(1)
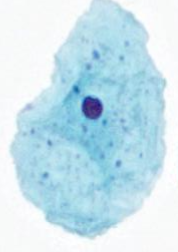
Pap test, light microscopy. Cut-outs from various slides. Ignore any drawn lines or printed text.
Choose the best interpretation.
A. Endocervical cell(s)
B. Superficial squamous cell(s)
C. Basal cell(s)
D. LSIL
B. Superficial squamous cell(s)
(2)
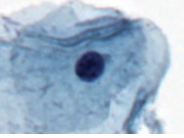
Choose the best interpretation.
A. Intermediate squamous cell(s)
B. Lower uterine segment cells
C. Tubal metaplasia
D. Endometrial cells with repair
A. Intermediate squamous cell(s)